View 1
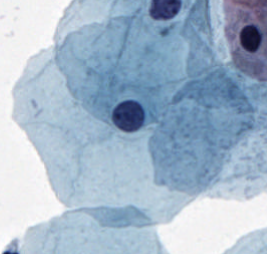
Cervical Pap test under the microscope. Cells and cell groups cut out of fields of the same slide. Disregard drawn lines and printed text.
Intermediate squamous cell(s). Category: normal cellular component.
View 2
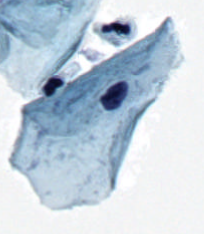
Intermediate squamous cell(s). Category: normal cellular component.
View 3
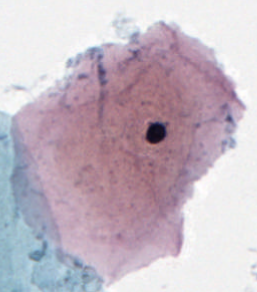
Superficial squamous cell(s).
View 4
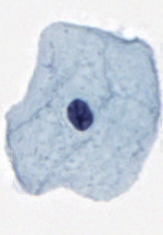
The finding here is intermediate squamous cell(s).
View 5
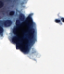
Interpretation: endocervical glandular cell(s).
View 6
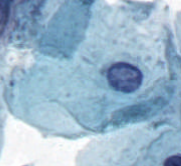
Interpretation: intermediate squamous cell(s).
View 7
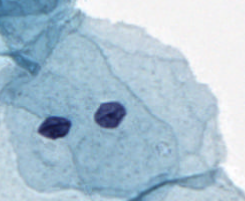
This shows intermediate squamous cell(s).
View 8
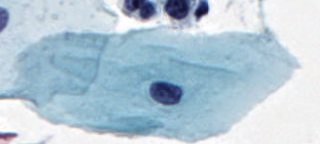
Intermediate squamous cell(s). Category: normal cellular component.